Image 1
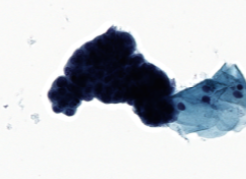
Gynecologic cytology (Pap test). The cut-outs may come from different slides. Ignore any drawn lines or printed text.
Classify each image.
Read as atypical endocervical cells, favor neoplastic.
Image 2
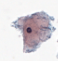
Superficial squamous cell(s). Category: normal cellular component.
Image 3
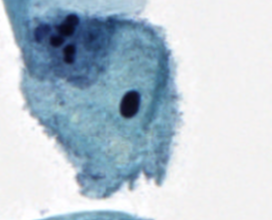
Superficial squamous cell(s). Category: normal cellular component.
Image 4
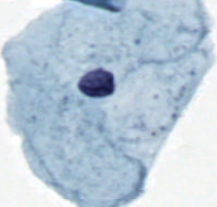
This shows intermediate squamous cell(s).
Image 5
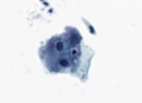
Shift in flora suggestive of bacterial vaginosis.